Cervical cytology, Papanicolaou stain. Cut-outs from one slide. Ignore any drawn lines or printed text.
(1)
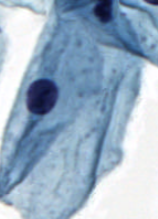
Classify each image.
Read as intermediate squamous cell(s).
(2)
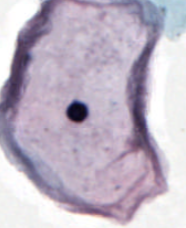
Interpretation: superficial squamous cell(s).
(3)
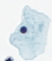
Superficial squamous cell(s). Category: normal cellular component.
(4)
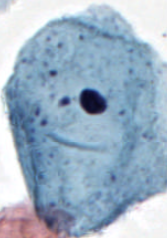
Superficial squamous cell(s).